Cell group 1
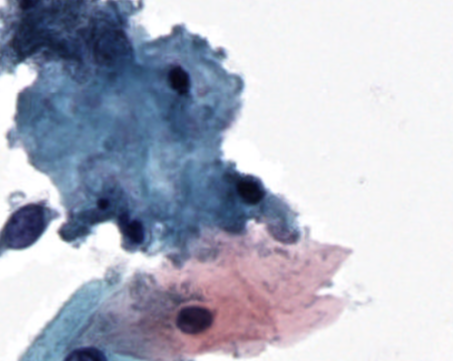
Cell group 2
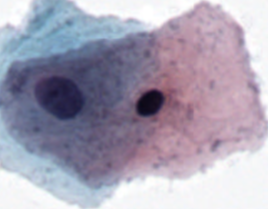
Papanicolaou-stained cervical cytology.
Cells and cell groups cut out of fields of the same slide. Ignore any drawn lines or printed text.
Cell group 1: Gardnerella vaginalis (shift in flora suggestive of bacterial vaginosis)
Cell group 2: superficial squamous cell(s)